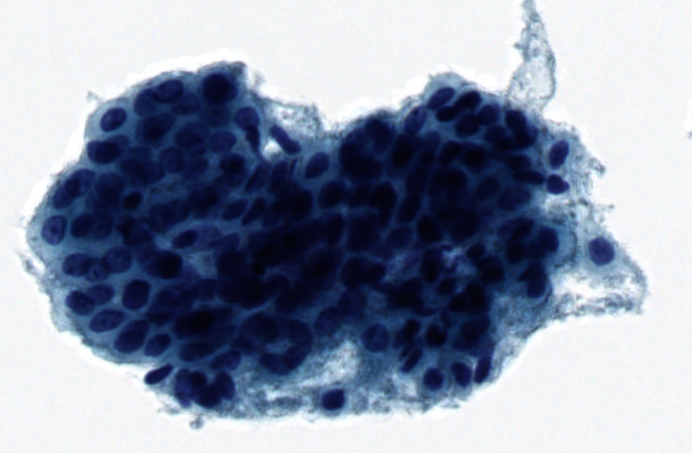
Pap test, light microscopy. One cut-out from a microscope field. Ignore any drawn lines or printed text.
Parabasal cell(s).